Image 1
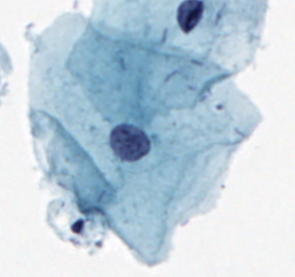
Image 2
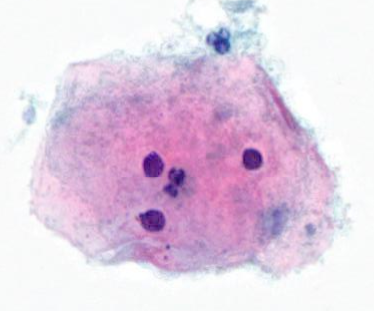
Gynecologic cytology (Pap test).
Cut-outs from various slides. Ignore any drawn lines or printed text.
{"image_1": "intermediate squamous cell(s)", "image_2": "Trichomonas vaginalis"}